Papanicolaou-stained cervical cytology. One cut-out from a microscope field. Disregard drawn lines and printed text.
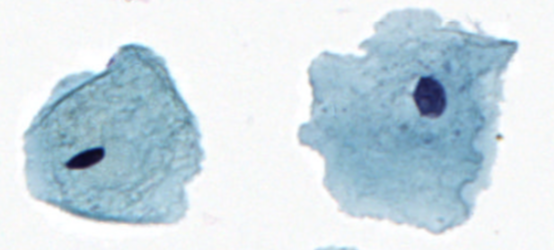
The finding here is intermediate squamous cell(s).